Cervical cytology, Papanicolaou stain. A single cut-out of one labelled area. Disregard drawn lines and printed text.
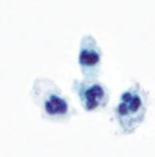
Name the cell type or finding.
This shows polymorphonuclear neutrophil(s).